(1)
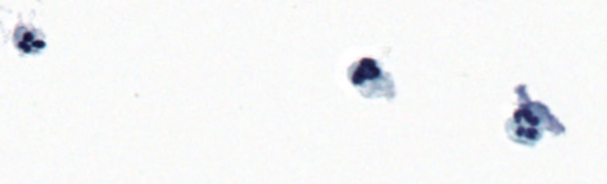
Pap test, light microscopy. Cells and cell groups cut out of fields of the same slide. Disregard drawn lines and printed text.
This shows polymorphonuclear neutrophil(s).
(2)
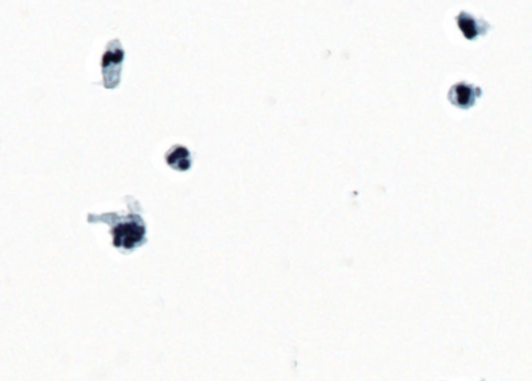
The finding here is polymorphonuclear neutrophil(s).
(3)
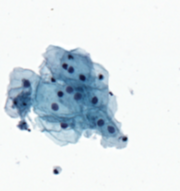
Intermediate squamous cell(s). Category: normal cellular component.